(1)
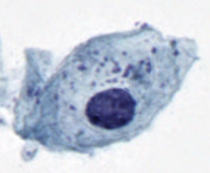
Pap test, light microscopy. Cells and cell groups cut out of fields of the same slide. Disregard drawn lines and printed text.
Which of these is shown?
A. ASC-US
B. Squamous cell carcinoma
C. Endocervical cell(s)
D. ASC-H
A. ASC-US
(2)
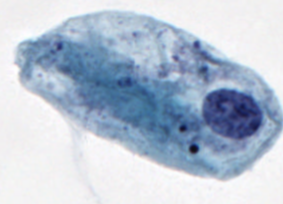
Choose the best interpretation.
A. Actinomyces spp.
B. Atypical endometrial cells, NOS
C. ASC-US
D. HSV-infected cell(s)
C. ASC-US